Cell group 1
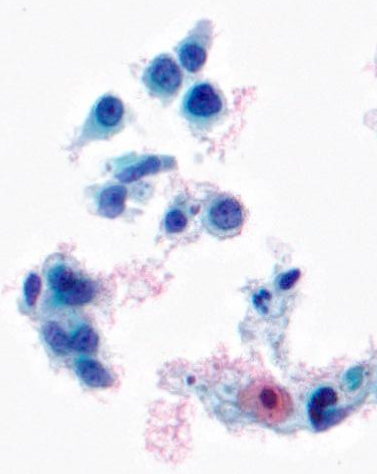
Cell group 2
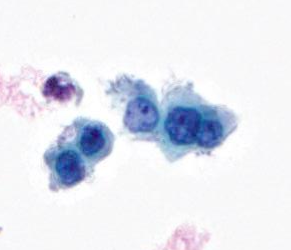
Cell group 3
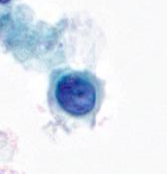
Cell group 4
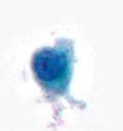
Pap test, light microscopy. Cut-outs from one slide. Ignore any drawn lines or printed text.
Cell group 1: squamous cell carcinoma
Cell group 2: HSIL
Cell group 3: HSIL
Cell group 4: HSIL